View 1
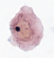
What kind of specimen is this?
Pap test, light microscopy.
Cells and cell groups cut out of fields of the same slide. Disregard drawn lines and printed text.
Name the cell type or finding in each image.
Read as superficial squamous cell(s).
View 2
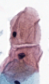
The finding here is superficial squamous cell(s).
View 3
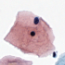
Interpretation: superficial squamous cell(s).
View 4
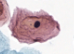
Superficial squamous cell(s).
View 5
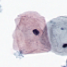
The finding here is superficial squamous cell(s).